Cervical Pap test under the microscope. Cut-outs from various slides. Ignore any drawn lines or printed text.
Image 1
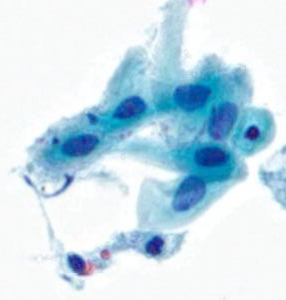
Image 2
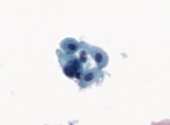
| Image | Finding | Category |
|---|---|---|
| 1 | squamous metaplasia | non-neoplastic finding |
| 2 | squamous metaplasia | non-neoplastic finding |